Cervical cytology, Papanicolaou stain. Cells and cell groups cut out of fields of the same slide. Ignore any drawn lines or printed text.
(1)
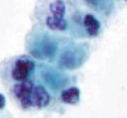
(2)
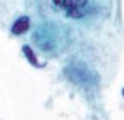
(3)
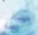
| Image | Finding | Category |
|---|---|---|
| 1 | Trichomonas vaginalis | organism |
| 2 | Trichomonas vaginalis | organism |
| 3 | Trichomonas vaginalis | organism |